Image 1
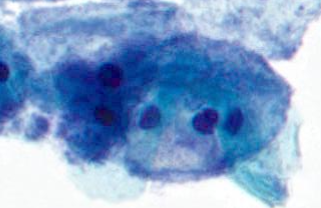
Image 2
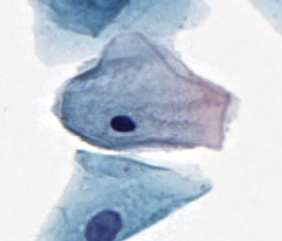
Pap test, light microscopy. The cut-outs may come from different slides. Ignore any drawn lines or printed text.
Image 1: shift in flora suggestive of bacterial vaginosis
Image 2: superficial squamous cell(s)